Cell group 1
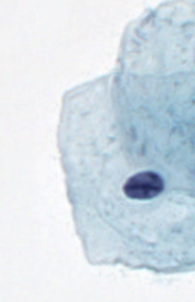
Pap test, light microscopy.
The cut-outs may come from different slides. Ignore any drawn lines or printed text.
Read as intermediate squamous cell(s).
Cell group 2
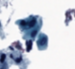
The finding here is squamous metaplasia.
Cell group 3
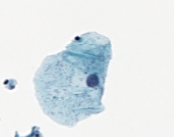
Intermediate squamous cell(s).
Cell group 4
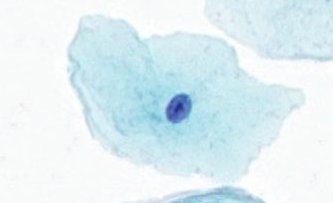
Intermediate squamous cell(s). Category: normal cellular component.
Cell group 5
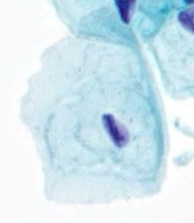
Read as intermediate squamous cell(s).